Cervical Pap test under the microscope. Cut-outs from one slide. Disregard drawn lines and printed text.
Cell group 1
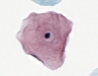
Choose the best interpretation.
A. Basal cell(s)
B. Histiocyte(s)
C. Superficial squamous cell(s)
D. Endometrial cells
C. Superficial squamous cell(s)
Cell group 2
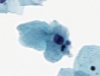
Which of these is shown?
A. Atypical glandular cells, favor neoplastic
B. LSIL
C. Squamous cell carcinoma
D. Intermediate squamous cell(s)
D. Intermediate squamous cell(s)